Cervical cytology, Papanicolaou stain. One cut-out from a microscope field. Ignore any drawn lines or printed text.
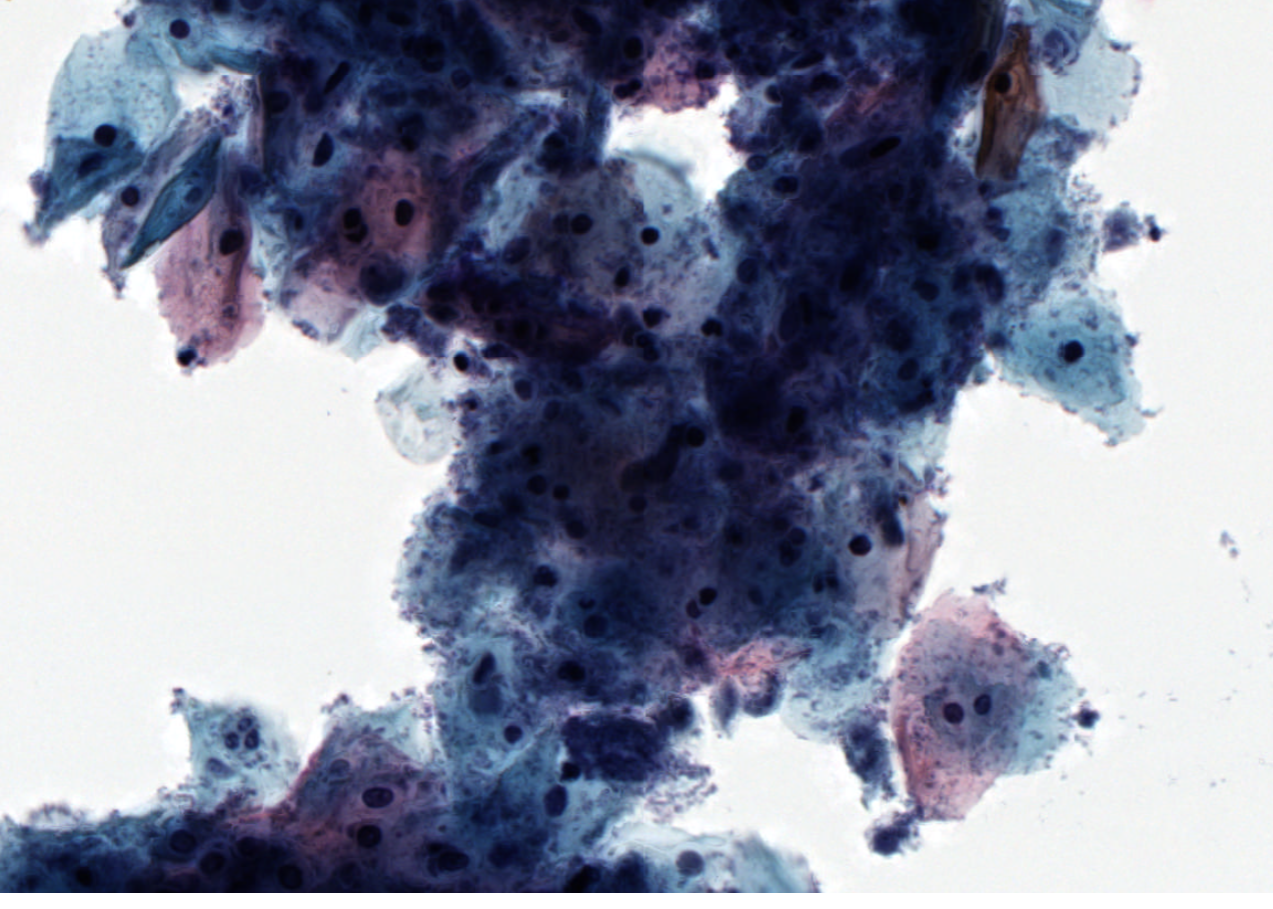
Seen here: shift in flora suggestive of bacterial vaginosis (category: organism).